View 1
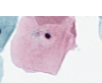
Papanicolaou-stained cervical cytology.
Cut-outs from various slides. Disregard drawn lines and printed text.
Superficial squamous cell(s).
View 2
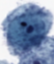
Seen here: Gardnerella vaginalis (category: organism).
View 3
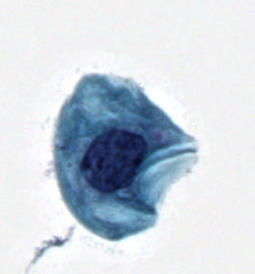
The finding here is atypical squamous cells of undetermined significance (ASC-US).
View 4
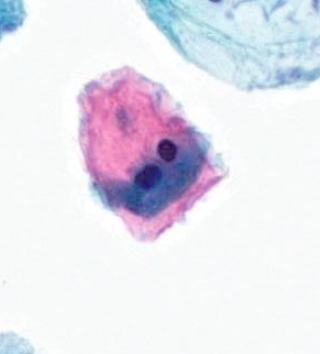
Read as superficial squamous cell(s).
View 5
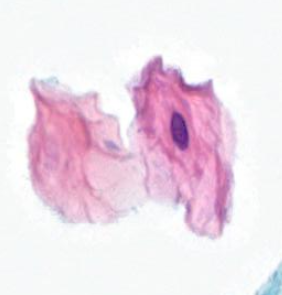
The finding here is superficial squamous cell(s).